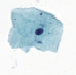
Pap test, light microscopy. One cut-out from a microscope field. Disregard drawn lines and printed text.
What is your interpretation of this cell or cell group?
Read as intermediate squamous cell(s).